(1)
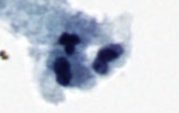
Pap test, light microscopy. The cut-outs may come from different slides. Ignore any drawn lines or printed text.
Neutrophil(s).
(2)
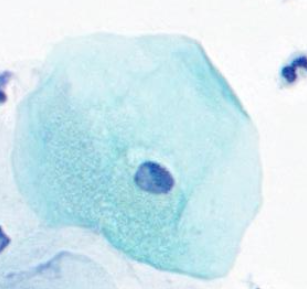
Read as intermediate squamous cell(s).